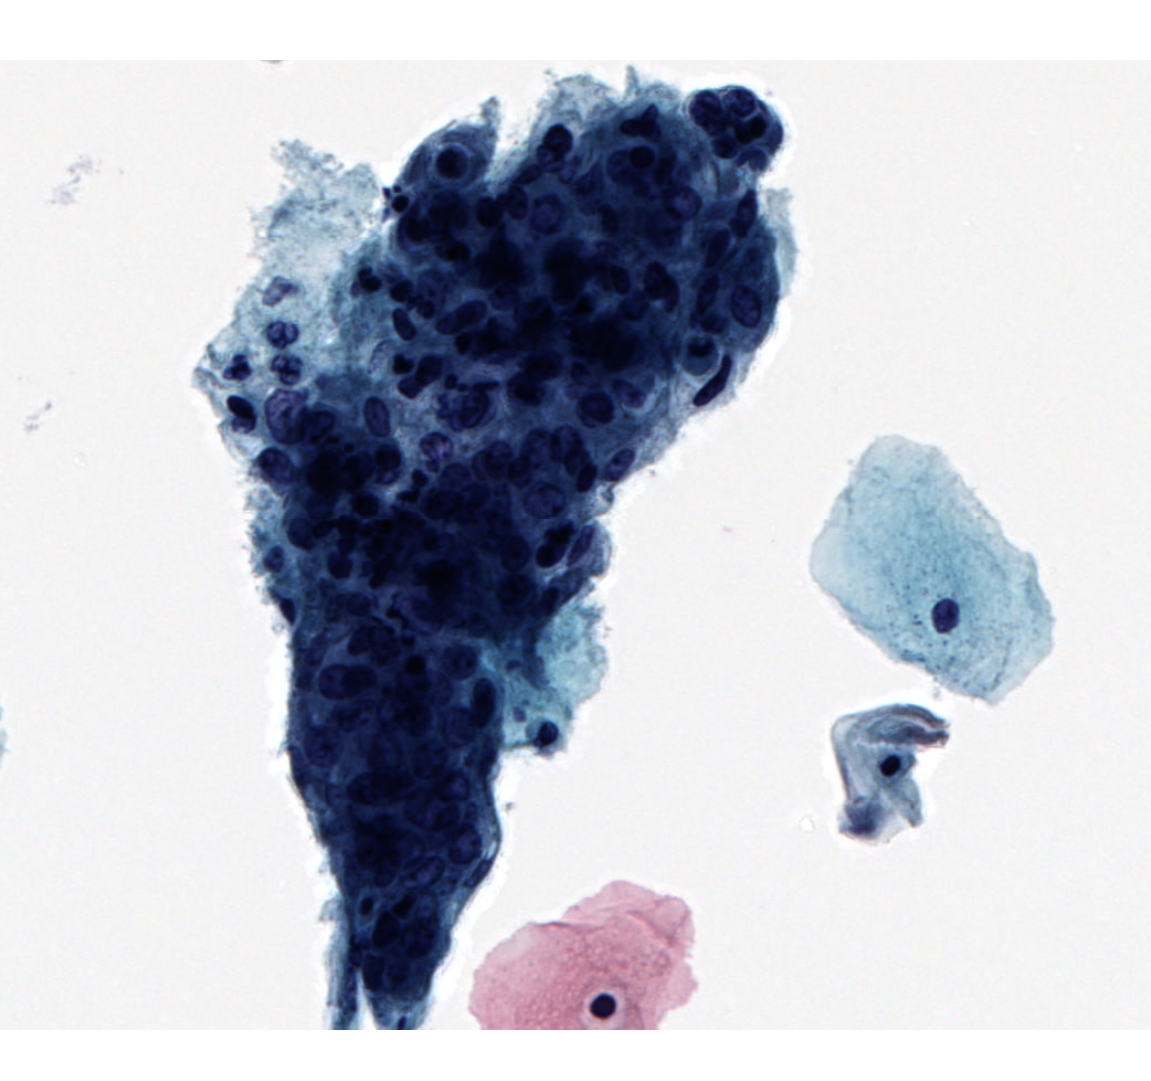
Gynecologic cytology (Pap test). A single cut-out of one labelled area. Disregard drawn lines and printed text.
Read as Gardnerella vaginalis (shift in flora suggestive of bacterial vaginosis).